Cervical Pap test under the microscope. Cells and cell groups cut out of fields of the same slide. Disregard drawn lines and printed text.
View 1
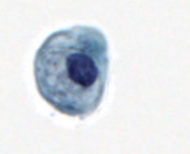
{"finding": "parabasal cell(s)", "category": "normal cellular component"}
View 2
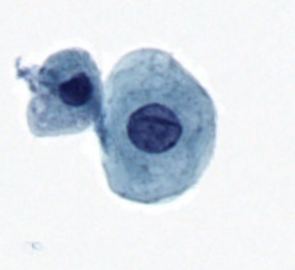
{"finding": "parabasal cell(s)", "category": "normal cellular component"}